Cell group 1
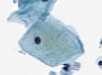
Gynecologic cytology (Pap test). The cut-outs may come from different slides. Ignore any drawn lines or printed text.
Pregnancy-associated change. Category: non-neoplastic finding.
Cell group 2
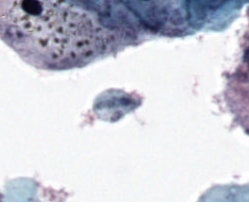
The finding here is Trichomonas vaginalis.
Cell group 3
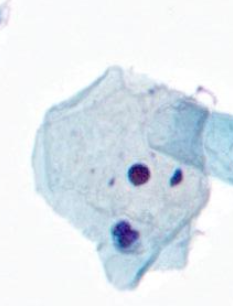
Read as superficial squamous cell(s).
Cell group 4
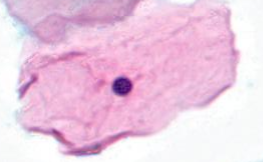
Superficial squamous cell(s).
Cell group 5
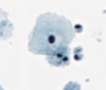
Interpretation: intermediate squamous cell(s).